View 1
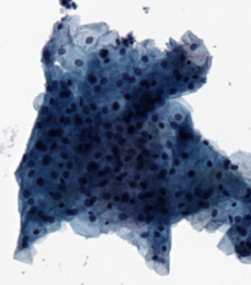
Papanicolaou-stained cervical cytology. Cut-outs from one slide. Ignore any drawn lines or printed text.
The finding here is squamous cell(s) with repair.
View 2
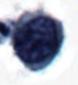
The finding here is HSIL.
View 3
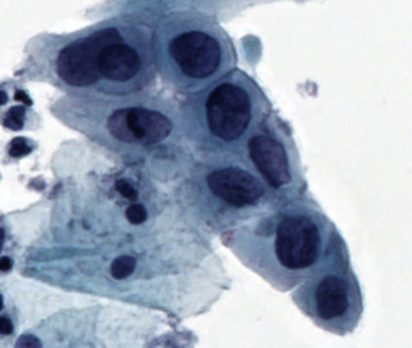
Read as ASC-H.
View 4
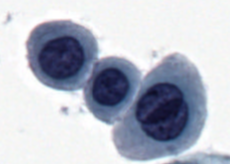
Seen here: ASC-H (category: epithelial cell abnormality, squamous).
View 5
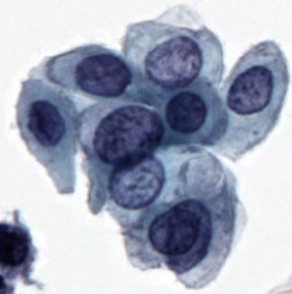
Seen here: endocervical cell(s) (category: normal cellular component).